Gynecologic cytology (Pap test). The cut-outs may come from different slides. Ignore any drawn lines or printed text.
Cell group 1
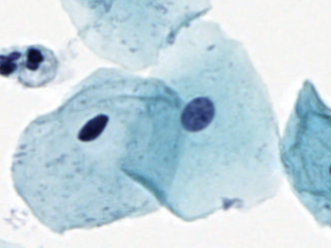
Read as intermediate squamous cell(s).
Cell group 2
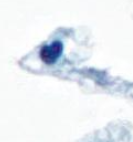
Neutrophil(s).
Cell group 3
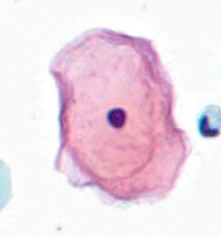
This shows superficial squamous cell(s).